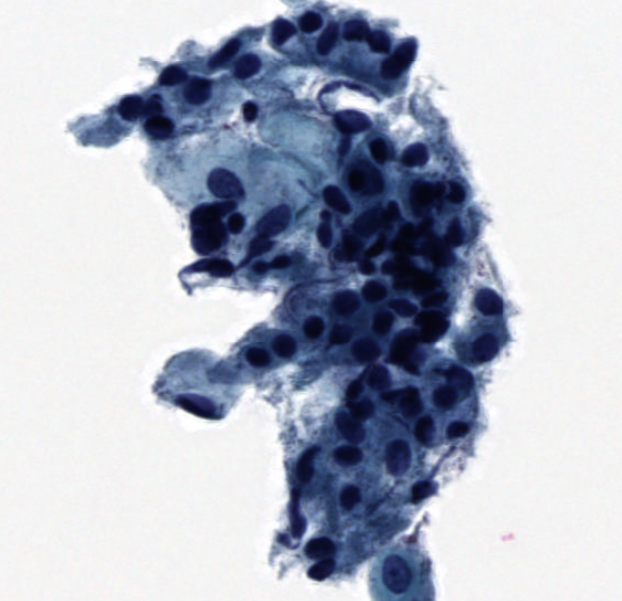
Cervical cytology, Papanicolaou stain.
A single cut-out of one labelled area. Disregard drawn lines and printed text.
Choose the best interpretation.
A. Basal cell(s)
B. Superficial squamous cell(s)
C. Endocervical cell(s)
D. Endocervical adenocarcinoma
C. Endocervical cell(s)